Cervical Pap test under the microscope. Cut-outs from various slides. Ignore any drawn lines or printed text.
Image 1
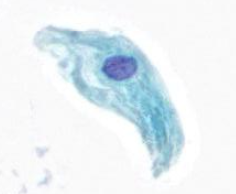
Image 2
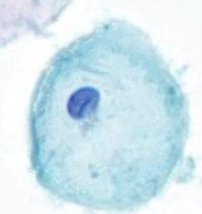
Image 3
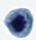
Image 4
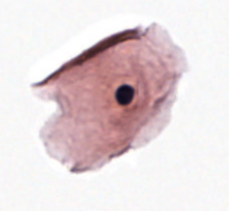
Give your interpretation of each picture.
Image 1: intermediate squamous cell(s)
Image 2: intermediate squamous cell(s)
Image 3: atypical squamous cells, cannot exclude HSIL (ASC-H)
Image 4: superficial squamous cell(s)